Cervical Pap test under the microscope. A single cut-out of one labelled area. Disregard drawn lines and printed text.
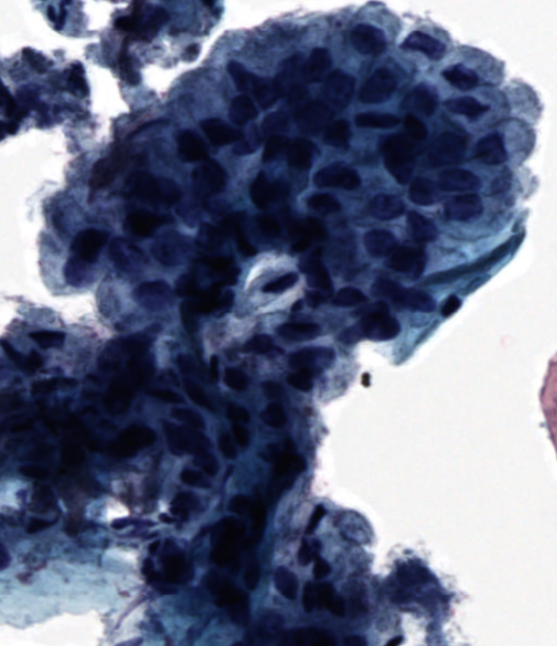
The finding here is endocervical cell(s).